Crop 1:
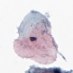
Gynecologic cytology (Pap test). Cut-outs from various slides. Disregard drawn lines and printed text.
Finding: superficial squamous cell(s)
Category: normal cellular component
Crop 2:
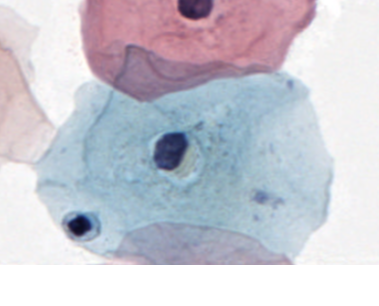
Finding: intermediate squamous cell(s)
Category: normal cellular component
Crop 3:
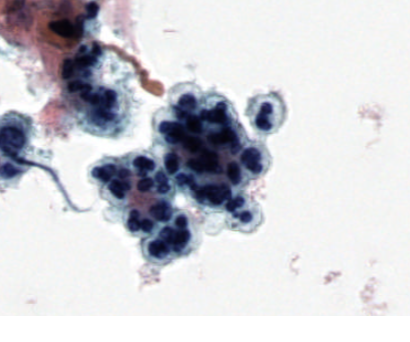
Finding: neutrophil(s)
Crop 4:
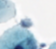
Finding: Trichomonas vaginalis
Category: organism
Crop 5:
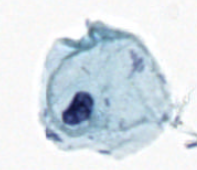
Finding: intermediate squamous cell(s)
Category: normal cellular component